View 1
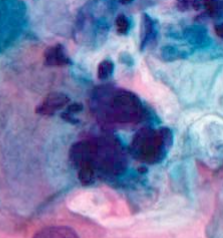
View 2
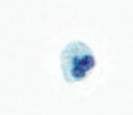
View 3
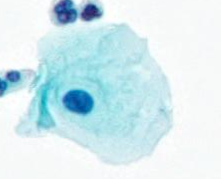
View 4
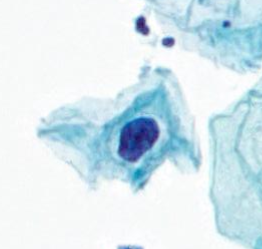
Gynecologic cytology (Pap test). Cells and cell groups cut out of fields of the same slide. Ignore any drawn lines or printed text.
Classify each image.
View 1: low-grade squamous intraepithelial lesion (LSIL)
View 2: neutrophil(s)
View 3: intermediate squamous cell(s)
View 4: low-grade squamous intraepithelial lesion (LSIL)